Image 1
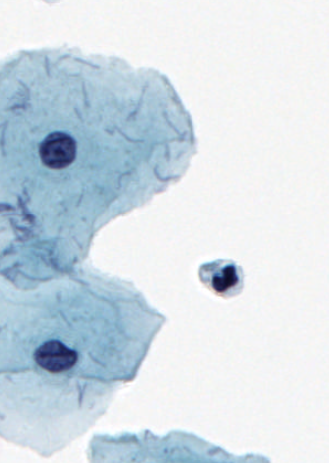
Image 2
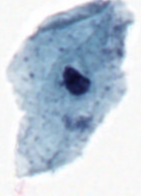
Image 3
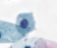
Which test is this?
Gynecologic cytology (Pap test).
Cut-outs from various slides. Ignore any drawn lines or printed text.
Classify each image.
Image 1: intermediate squamous cell(s)
Image 2: intermediate squamous cell(s)
Image 3: squamous metaplasia